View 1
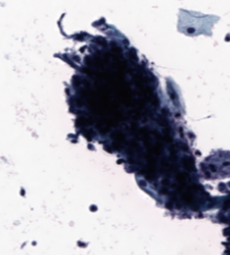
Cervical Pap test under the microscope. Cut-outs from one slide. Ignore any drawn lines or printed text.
Interpretation: squamous cell(s) with repair.
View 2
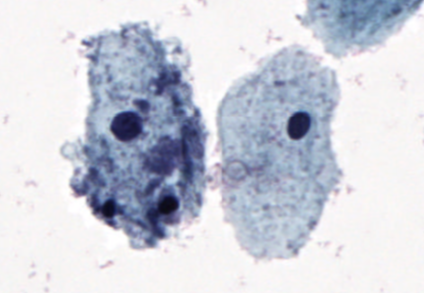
Superficial squamous cell(s). Category: normal cellular component.
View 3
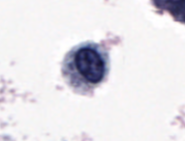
Histiocyte(s).
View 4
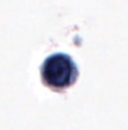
This shows lymphocyte(s).
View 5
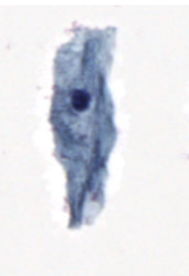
Superficial squamous cell(s).